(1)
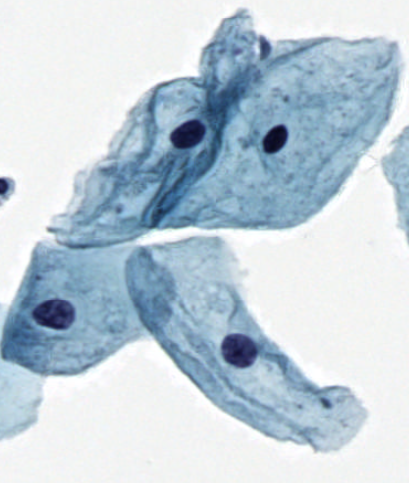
Papanicolaou-stained cervical cytology.
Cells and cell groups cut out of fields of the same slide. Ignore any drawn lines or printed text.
Interpretation: intermediate squamous cell(s).
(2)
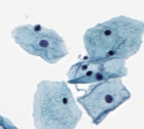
This shows intermediate squamous cell(s).
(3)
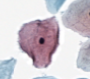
Read as superficial squamous cell(s).
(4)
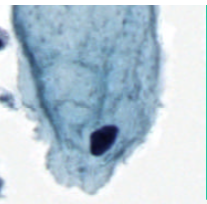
The finding here is intermediate squamous cell(s).
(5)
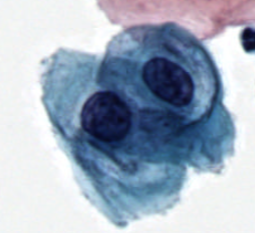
Seen here: LSIL (category: epithelial cell abnormality, squamous).
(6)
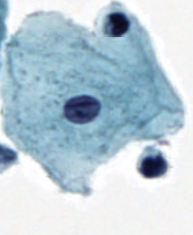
Intermediate squamous cell(s). Category: normal cellular component.
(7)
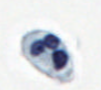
Polymorphonuclear neutrophil(s).
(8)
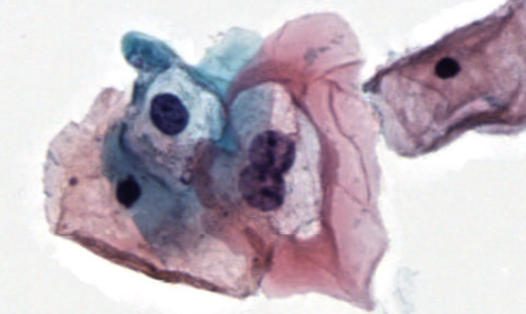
Interpretation: LSIL.